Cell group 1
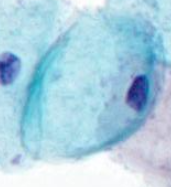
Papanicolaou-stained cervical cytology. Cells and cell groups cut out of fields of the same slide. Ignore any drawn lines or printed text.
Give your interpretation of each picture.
Superficial squamous cell(s).
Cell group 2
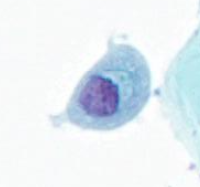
The finding here is ASC-H.
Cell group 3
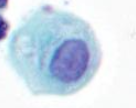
The finding here is ASC-H.
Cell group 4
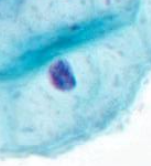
This shows superficial squamous cell(s).
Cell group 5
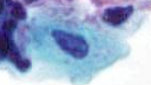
Read as superficial squamous cell(s).
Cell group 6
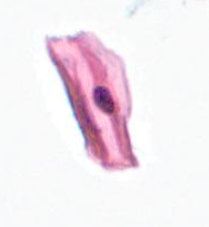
The finding here is ASC-US.